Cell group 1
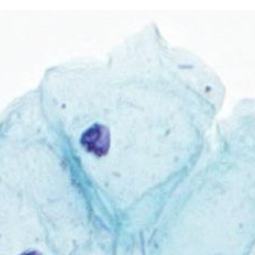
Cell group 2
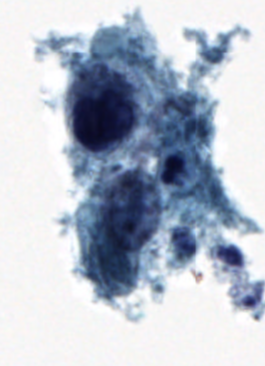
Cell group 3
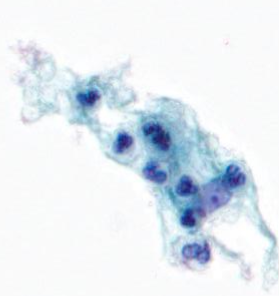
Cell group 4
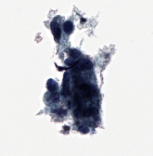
Pap test, light microscopy.
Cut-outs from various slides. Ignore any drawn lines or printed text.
{"cell_group_1": "superficial squamous cell(s)", "cell_group_2": "HSIL", "cell_group_3": "neutrophil(s)", "cell_group_4": "HSIL"}